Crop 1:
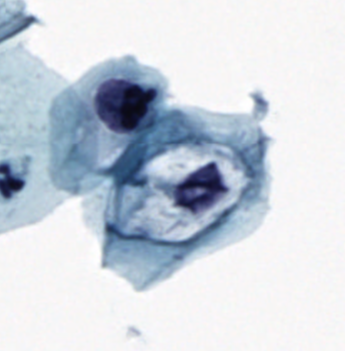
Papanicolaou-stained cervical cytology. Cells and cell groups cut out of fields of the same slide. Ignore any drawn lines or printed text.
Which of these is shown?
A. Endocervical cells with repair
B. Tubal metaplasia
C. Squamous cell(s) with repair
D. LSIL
D. LSIL
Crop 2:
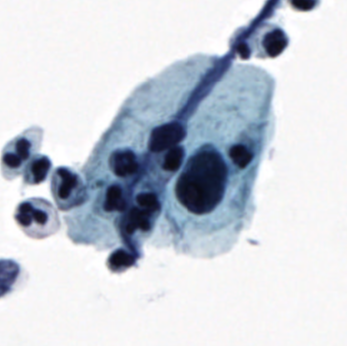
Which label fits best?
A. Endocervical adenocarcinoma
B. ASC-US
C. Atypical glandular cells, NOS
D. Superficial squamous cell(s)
B. ASC-US
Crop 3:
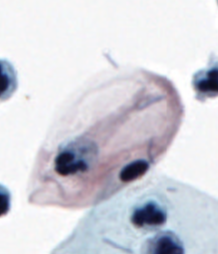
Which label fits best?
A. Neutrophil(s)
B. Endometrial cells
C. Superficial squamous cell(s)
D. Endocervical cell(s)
C. Superficial squamous cell(s)